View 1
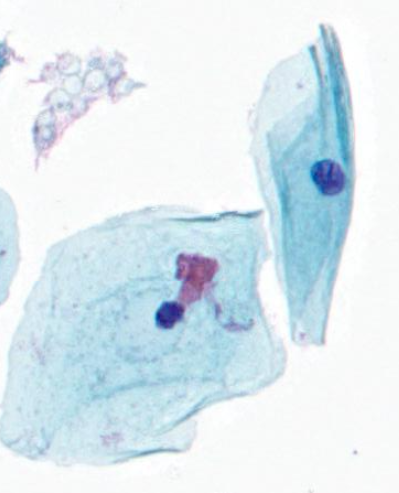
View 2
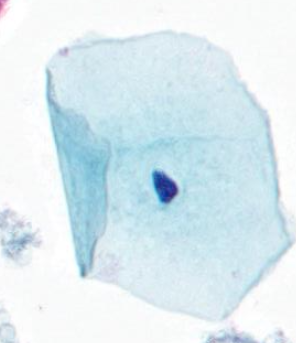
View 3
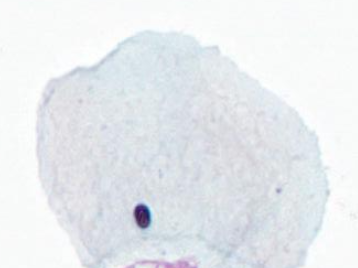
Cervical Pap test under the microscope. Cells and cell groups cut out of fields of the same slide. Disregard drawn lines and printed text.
View 1: intermediate squamous cell(s)
View 2: superficial squamous cell(s)
View 3: superficial squamous cell(s)